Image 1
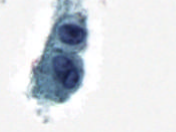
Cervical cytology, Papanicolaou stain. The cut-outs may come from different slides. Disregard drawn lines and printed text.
Finding: LSIL
Category: epithelial cell abnormality, squamous
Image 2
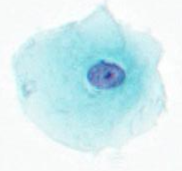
Finding: intermediate squamous cell(s)
Category: normal cellular component
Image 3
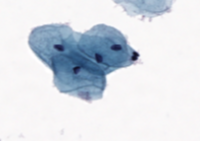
Finding: intermediate squamous cell(s)
Category: normal cellular component
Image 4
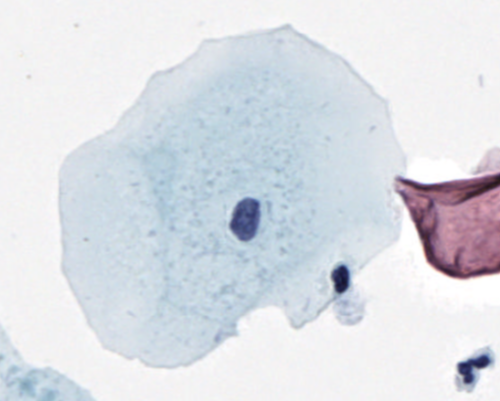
Finding: intermediate squamous cell(s)
Category: normal cellular component
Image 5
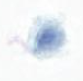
Finding: Trichomonas vaginalis
Category: organism
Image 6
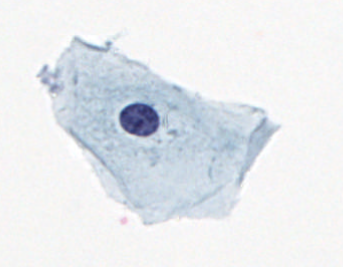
Finding: intermediate squamous cell(s)
Category: normal cellular component